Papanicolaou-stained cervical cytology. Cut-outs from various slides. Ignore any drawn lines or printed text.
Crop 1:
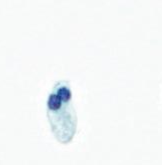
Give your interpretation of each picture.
The finding here is neutrophil(s).
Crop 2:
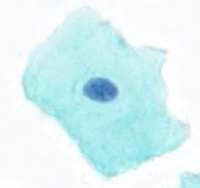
Intermediate squamous cell(s).
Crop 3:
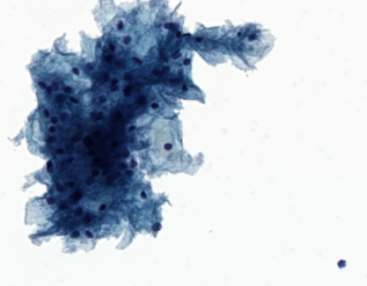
This shows Gardnerella vaginalis.
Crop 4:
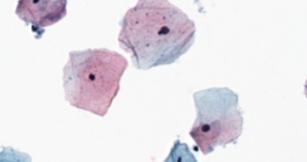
Read as superficial squamous cell(s).
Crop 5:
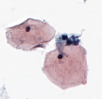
Superficial squamous cell(s). Category: normal cellular component.
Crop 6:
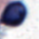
This shows lymphocyte(s).
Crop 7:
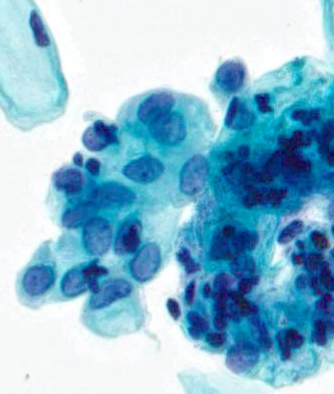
Interpretation: squamous metaplasia.
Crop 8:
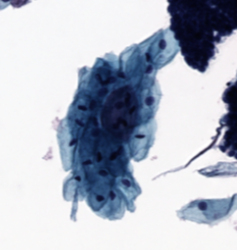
Interpretation: intermediate squamous cell(s).